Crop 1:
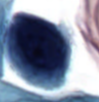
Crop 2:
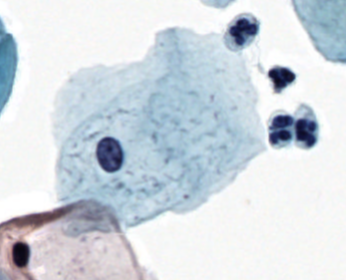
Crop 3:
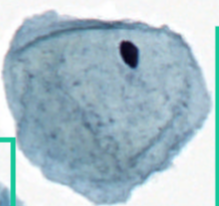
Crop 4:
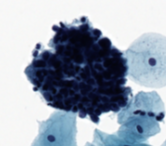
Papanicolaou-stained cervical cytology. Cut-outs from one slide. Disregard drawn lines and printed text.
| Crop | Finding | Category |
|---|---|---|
| 1 | atypical glandular cells, favor neoplastic (AGC-FN) | epithelial cell abnormality, glandular |
| 2 | intermediate squamous cell(s) | normal cellular component |
| 3 | superficial squamous cell(s) | normal cellular component |
| 4 | adenocarcinoma in situ (AIS) | epithelial cell abnormality, glandular |